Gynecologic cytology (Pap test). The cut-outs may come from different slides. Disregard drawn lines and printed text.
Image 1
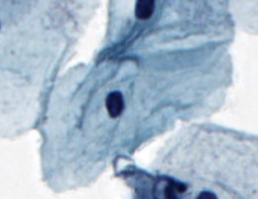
Superficial squamous cell(s). Category: normal cellular component.
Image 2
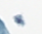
Seen here: Trichomonas vaginalis (category: organism).
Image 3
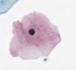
Seen here: superficial squamous cell(s) (category: normal cellular component).
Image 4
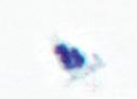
Neutrophil(s).
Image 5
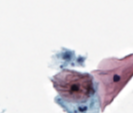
Trichomonas vaginalis.